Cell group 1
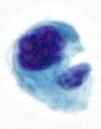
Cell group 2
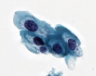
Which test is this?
Pap test, light microscopy.
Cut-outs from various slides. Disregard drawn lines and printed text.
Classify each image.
Cell group 1: cell(s) infected with herpes simplex virus (HSV)
Cell group 2: LSIL